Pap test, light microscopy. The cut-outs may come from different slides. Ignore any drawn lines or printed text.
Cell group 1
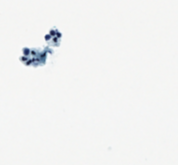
The finding here is neutrophil(s).
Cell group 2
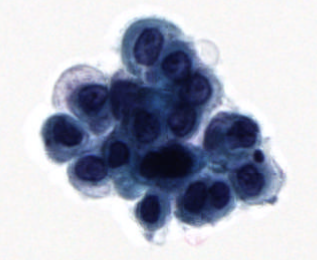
Seen here: HSIL (category: epithelial cell abnormality, squamous).
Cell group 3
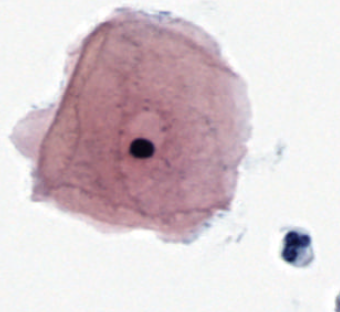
This shows superficial squamous cell(s).
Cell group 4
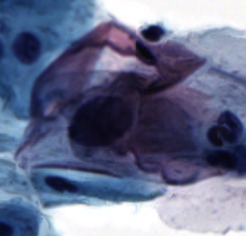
Read as LSIL.
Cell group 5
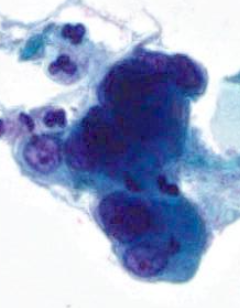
Cell(s) infected with herpes simplex virus (HSV). Category: organism.
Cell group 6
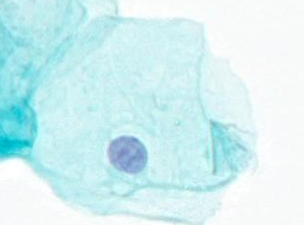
Read as intermediate squamous cell(s).